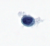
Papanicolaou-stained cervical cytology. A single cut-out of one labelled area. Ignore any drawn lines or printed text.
Finding: atypical squamous cells, cannot exclude HSIL (ASC-H)
Category: epithelial cell abnormality, squamous